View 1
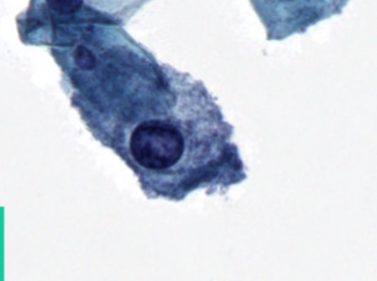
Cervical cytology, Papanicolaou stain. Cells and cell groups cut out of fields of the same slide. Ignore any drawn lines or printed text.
The finding here is LSIL.
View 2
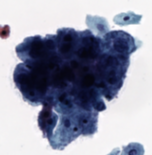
Read as HSIL.
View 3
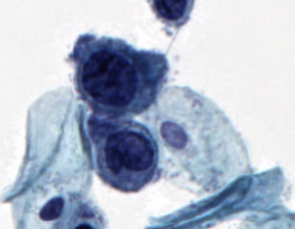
Atypical squamous cells, cannot exclude HSIL (ASC-H).
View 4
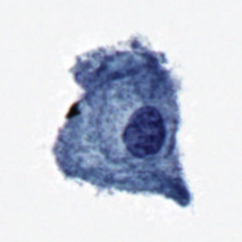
LSIL. Category: epithelial cell abnormality, squamous.
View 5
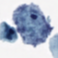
Gardnerella vaginalis (shift in flora suggestive of bacterial vaginosis). Category: organism.